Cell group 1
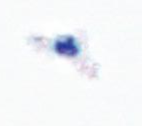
Papanicolaou-stained cervical cytology.
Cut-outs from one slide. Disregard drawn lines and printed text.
Read as polymorphonuclear neutrophil(s).
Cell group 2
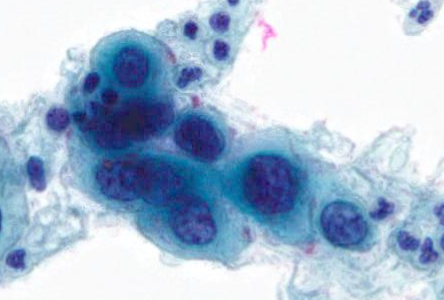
Interpretation: atypical squamous cells, cannot exclude HSIL (ASC-H).
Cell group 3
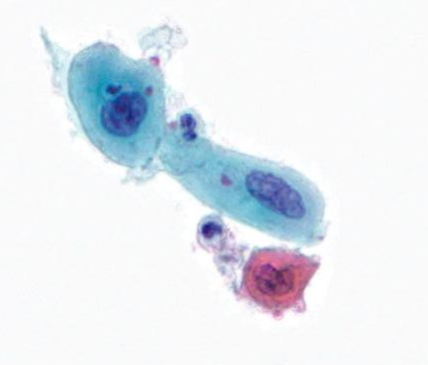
This shows atypical squamous cells, cannot exclude HSIL (ASC-H).
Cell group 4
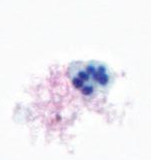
Polymorphonuclear neutrophil(s).